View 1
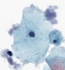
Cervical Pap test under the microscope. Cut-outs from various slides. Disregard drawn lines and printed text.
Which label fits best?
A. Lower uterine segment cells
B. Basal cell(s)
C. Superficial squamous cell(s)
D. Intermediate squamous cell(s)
D. Intermediate squamous cell(s)
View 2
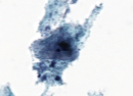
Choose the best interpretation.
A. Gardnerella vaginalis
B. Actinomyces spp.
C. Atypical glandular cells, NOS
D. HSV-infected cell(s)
A. Gardnerella vaginalis
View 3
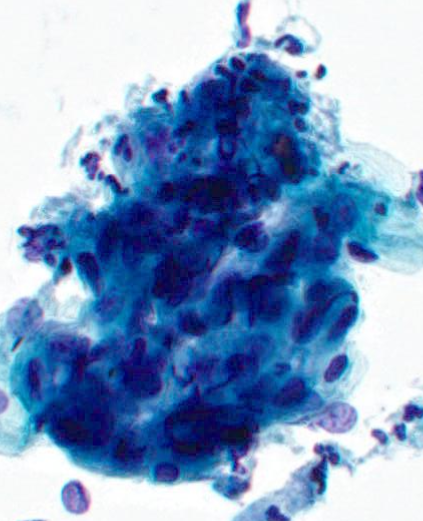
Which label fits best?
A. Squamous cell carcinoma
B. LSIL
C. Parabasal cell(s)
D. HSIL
D. HSIL